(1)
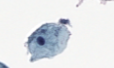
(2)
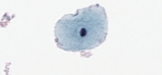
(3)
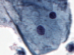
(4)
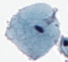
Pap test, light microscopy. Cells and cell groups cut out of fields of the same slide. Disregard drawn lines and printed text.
Image 1: intermediate squamous cell(s)
Image 2: intermediate squamous cell(s)
Image 3: intermediate squamous cell(s)
Image 4: intermediate squamous cell(s)